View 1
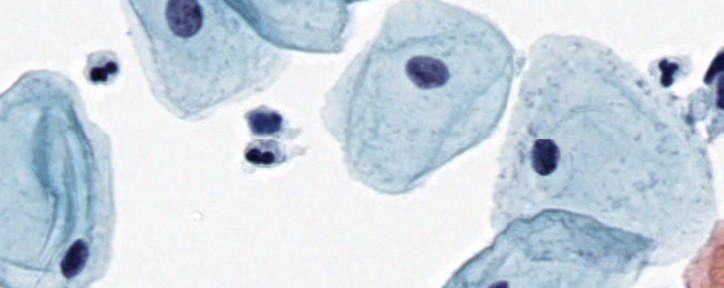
Cervical Pap test under the microscope.
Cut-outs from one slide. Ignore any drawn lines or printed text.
Finding: intermediate squamous cell(s)
Category: normal cellular component
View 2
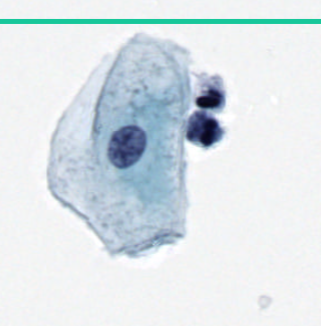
Finding: intermediate squamous cell(s)
Category: normal cellular component
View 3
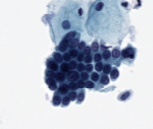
Finding: endocervical glandular cell(s)
Category: normal cellular component
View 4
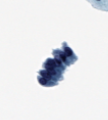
Finding: endocervical glandular cell(s)
Category: normal cellular component